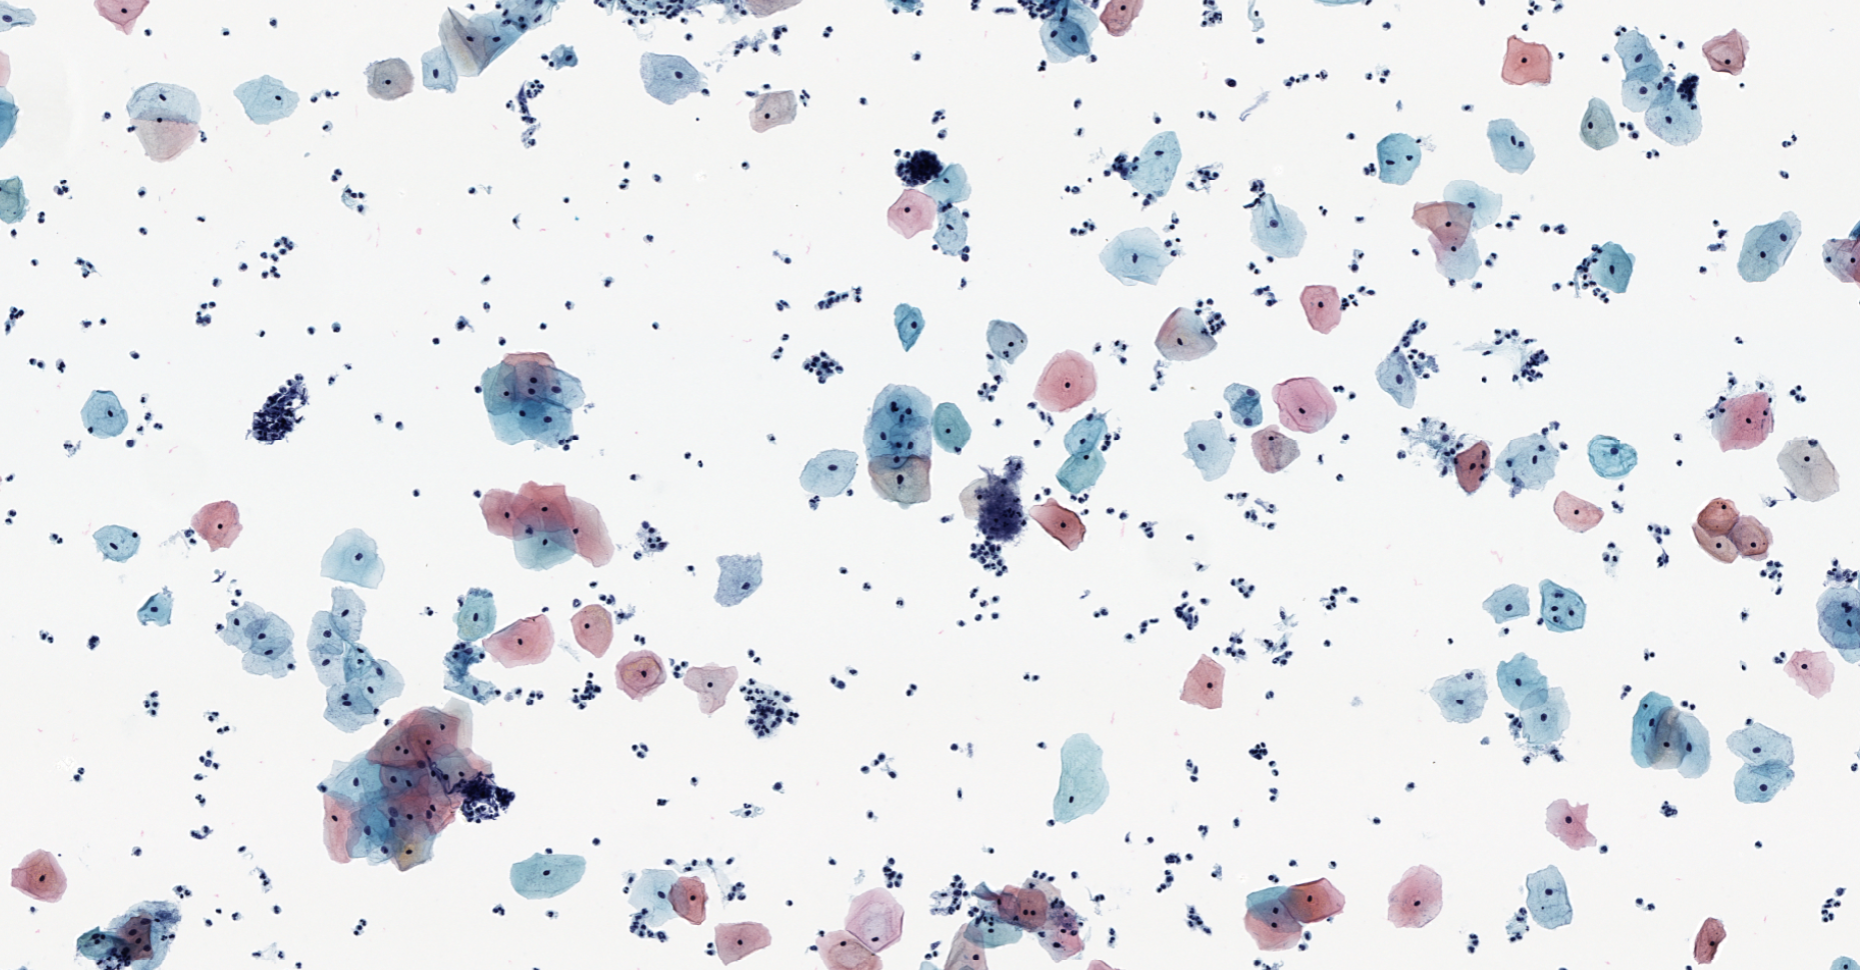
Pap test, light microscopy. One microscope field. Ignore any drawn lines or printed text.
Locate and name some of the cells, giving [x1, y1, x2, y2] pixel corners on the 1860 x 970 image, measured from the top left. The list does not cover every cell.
Intermediate squamous cell(s) at [862, 449, 935, 512]